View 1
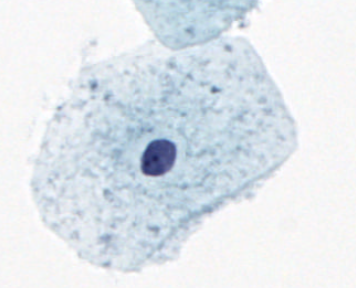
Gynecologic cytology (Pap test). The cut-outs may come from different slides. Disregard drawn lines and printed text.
Intermediate squamous cell(s). Category: normal cellular component.
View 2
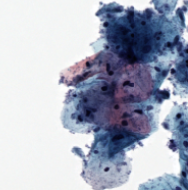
Gardnerella vaginalis (shift in flora suggestive of bacterial vaginosis).
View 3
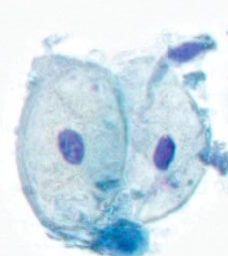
Interpretation: intermediate squamous cell(s).
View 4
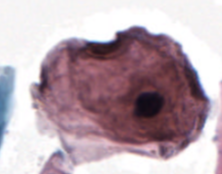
Read as superficial squamous cell(s).
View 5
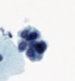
Interpretation: high-grade squamous intraepithelial lesion (HSIL).
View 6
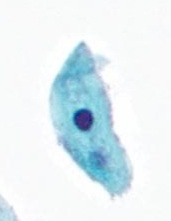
Interpretation: superficial squamous cell(s).